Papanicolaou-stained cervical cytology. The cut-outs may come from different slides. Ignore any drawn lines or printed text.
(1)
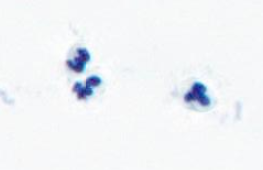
Polymorphonuclear neutrophil(s).
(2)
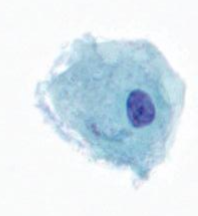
Intermediate squamous cell(s). Category: normal cellular component.